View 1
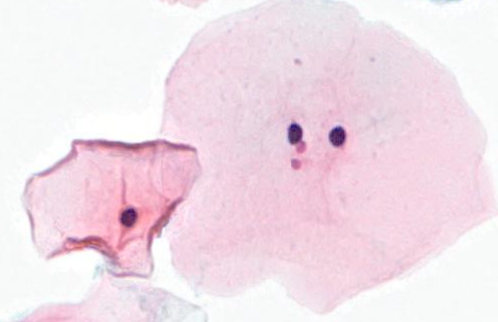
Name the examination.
Pap test, light microscopy.
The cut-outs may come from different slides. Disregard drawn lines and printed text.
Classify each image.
The finding here is superficial squamous cell(s).
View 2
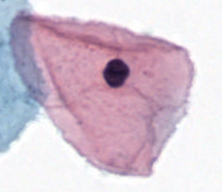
This shows superficial squamous cell(s).
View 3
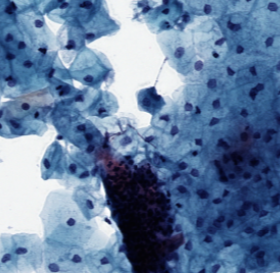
The finding here is Candida spp.
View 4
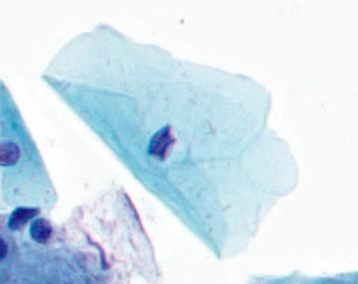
Seen here: intermediate squamous cell(s) (category: normal cellular component).
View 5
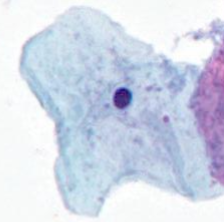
This shows superficial squamous cell(s).
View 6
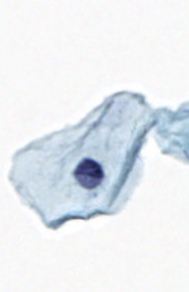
This shows intermediate squamous cell(s).
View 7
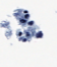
Polymorphonuclear neutrophil(s).
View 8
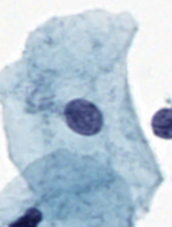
Seen here: intermediate squamous cell(s) (category: normal cellular component).